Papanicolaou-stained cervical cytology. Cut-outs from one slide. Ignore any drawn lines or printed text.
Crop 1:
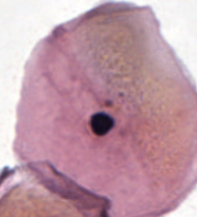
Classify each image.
Read as superficial squamous cell(s).
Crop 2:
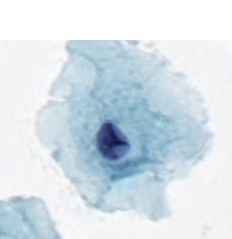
This shows intermediate squamous cell(s).
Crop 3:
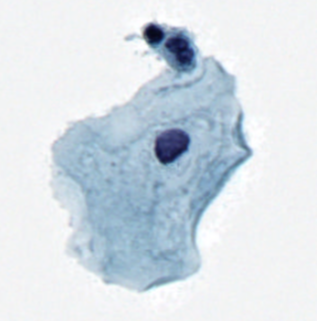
Seen here: intermediate squamous cell(s) (category: normal cellular component).
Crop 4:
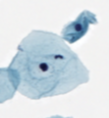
Read as intermediate squamous cell(s).
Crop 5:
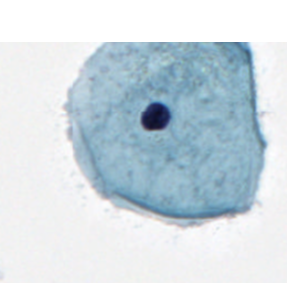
The finding here is intermediate squamous cell(s).
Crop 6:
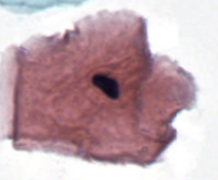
Read as superficial squamous cell(s).
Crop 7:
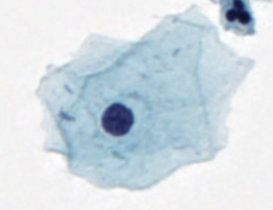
The finding here is intermediate squamous cell(s).
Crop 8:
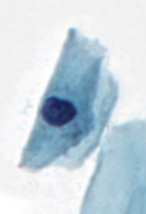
Intermediate squamous cell(s). Category: normal cellular component.